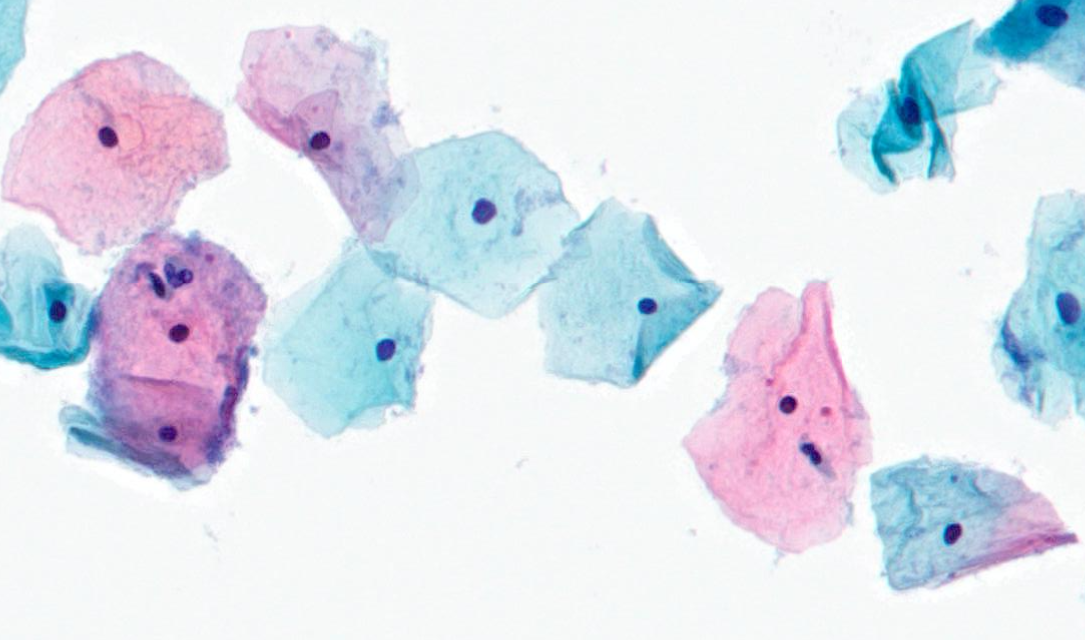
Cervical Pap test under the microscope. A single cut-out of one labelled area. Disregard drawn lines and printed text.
{"finding": "superficial squamous cell(s)", "category": "normal cellular component"}